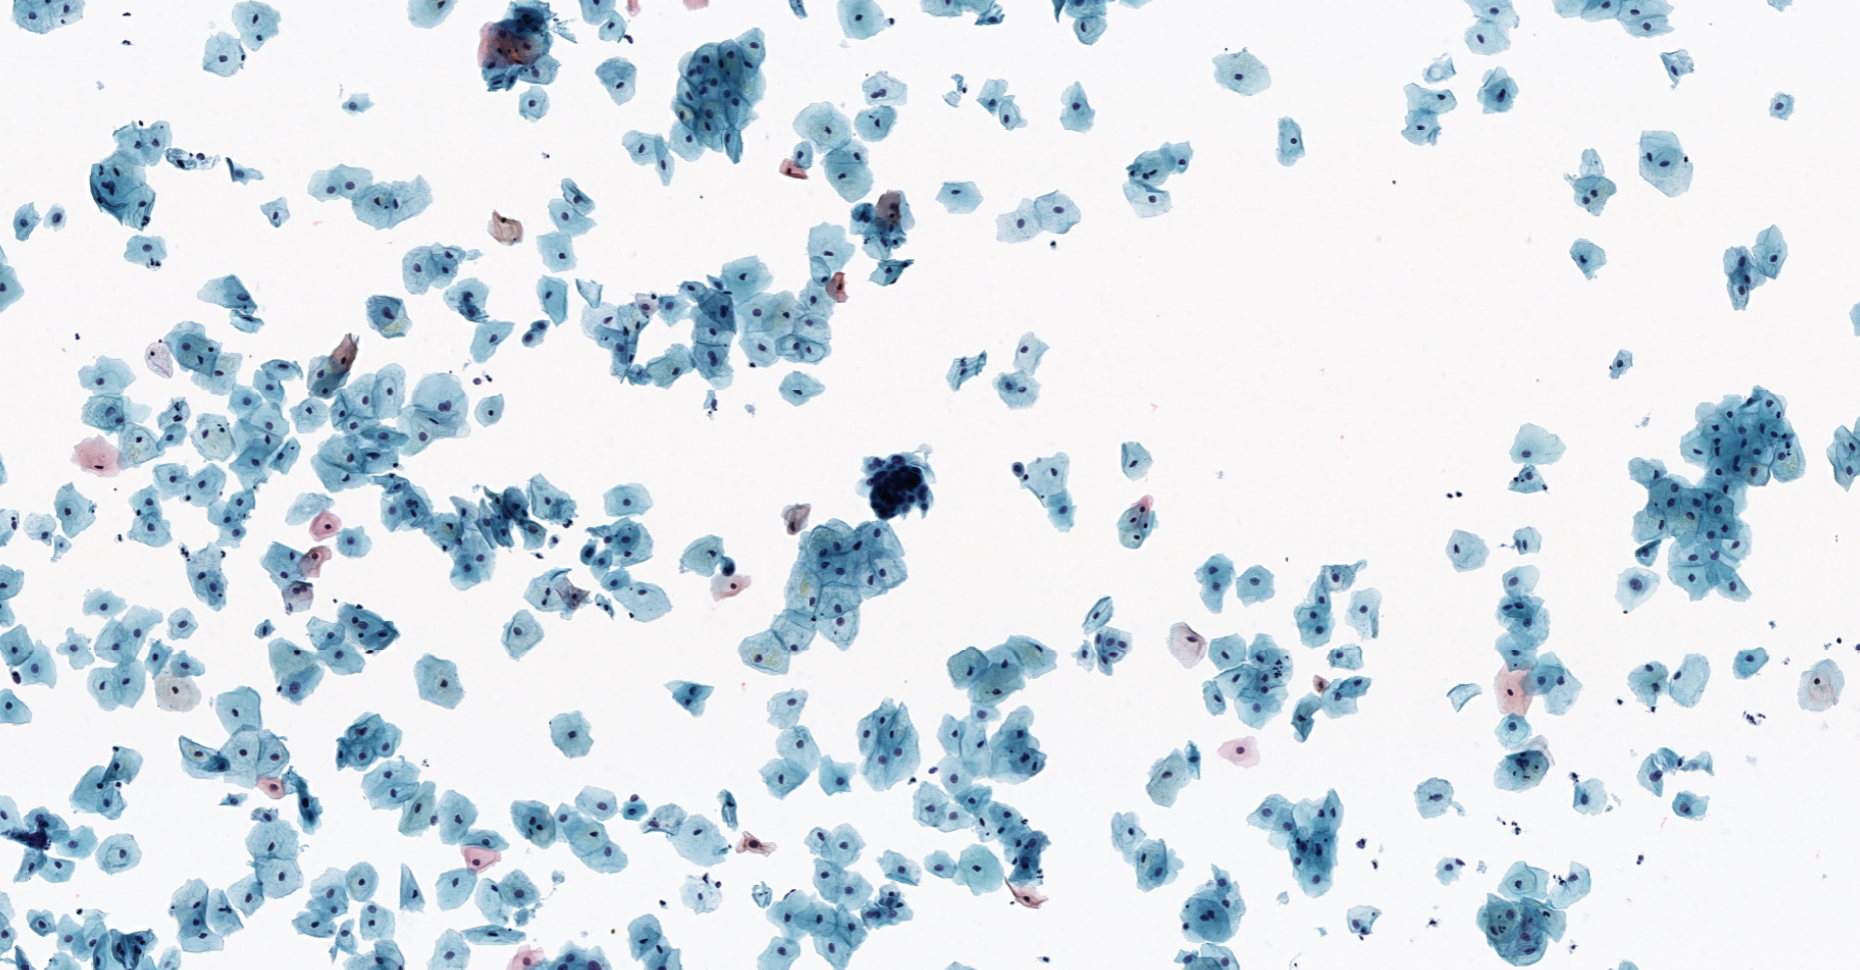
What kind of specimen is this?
Cervical Pap test under the microscope.
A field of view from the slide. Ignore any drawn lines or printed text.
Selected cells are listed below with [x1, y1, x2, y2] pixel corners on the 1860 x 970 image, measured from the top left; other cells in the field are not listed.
Squamous metaplasia at [517, 314, 558, 353]
High-grade squamous intraepithelial lesion (HSIL) at [826, 416, 964, 534]